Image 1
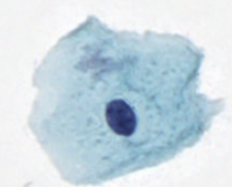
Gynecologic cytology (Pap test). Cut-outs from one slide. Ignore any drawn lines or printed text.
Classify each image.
Intermediate squamous cell(s).
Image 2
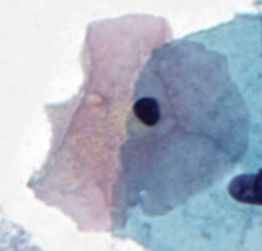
Interpretation: superficial squamous cell(s).
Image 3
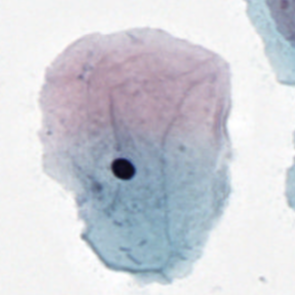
Interpretation: superficial squamous cell(s).
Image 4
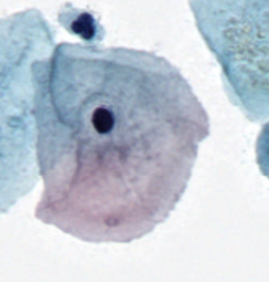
The finding here is superficial squamous cell(s).